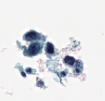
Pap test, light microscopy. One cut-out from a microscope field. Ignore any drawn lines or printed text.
Read as HSIL.